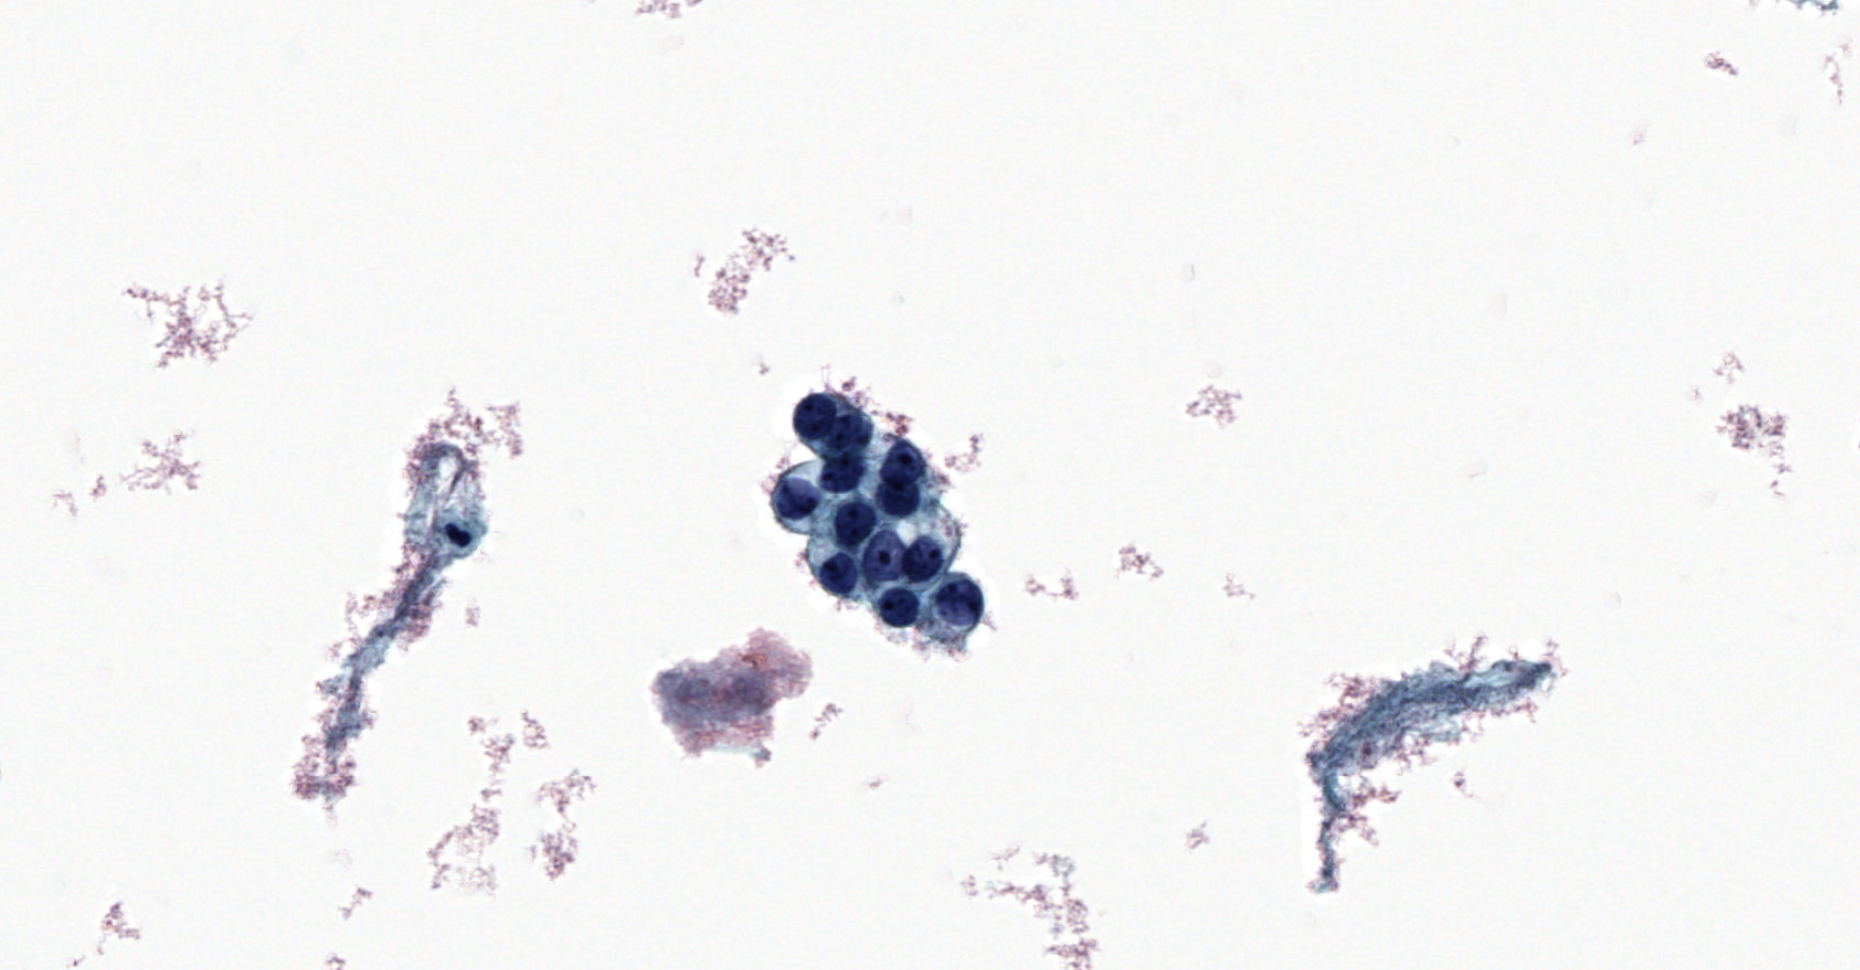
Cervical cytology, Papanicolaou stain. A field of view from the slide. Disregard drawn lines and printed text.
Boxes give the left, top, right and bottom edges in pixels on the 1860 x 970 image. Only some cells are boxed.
1. Endocervical adenocarcinoma: left=660, top=325, right=1096, bottom=744